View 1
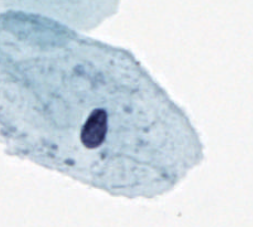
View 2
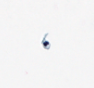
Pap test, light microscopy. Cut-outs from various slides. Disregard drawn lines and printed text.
View 1: intermediate squamous cell(s)
View 2: polymorphonuclear neutrophil(s)